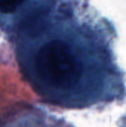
Cervical cytology, Papanicolaou stain.
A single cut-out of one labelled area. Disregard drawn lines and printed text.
Finding: LSIL
Category: epithelial cell abnormality, squamous